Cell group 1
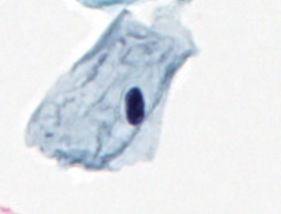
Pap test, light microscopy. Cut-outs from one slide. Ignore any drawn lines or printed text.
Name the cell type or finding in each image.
Intermediate squamous cell(s). Category: normal cellular component.
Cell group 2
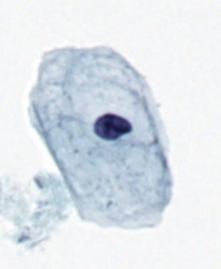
This shows intermediate squamous cell(s).
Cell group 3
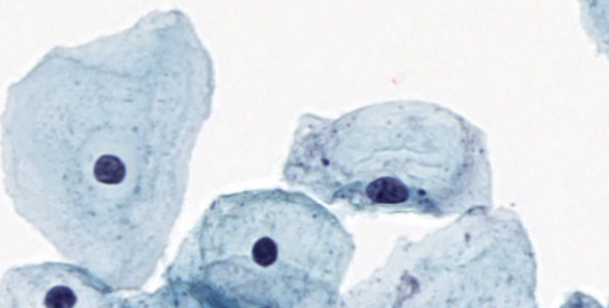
Intermediate squamous cell(s). Category: normal cellular component.